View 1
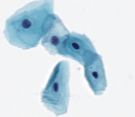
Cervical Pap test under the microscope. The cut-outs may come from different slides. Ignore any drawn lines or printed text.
Finding: intermediate squamous cell(s)
Category: normal cellular component
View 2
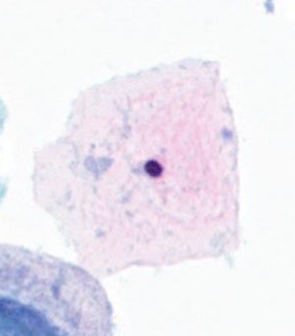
Finding: superficial squamous cell(s)
Category: normal cellular component
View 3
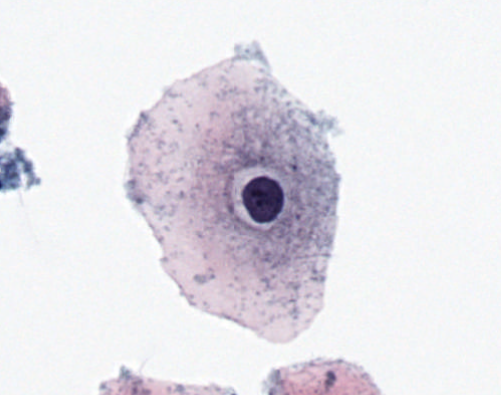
Finding: squamous cell(s) with a perinuclear halo
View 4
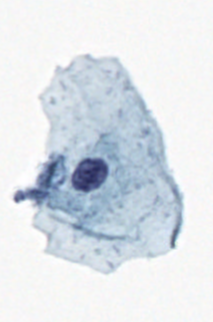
Finding: intermediate squamous cell(s)
Category: normal cellular component
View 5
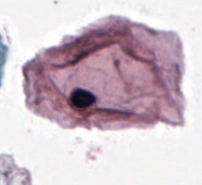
Finding: superficial squamous cell(s)
Category: normal cellular component